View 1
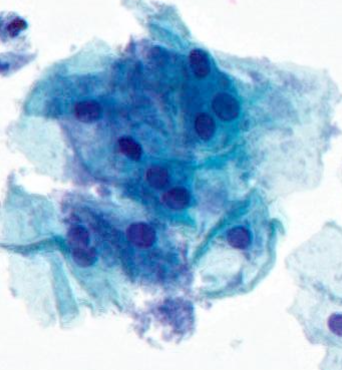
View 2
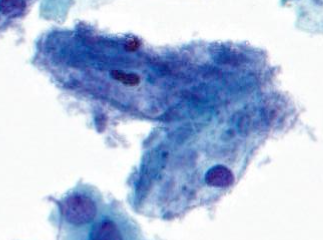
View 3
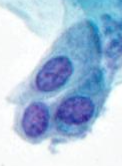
Papanicolaou-stained cervical cytology.
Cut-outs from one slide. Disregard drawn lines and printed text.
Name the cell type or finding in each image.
View 1: Gardnerella vaginalis (shift in flora suggestive of bacterial vaginosis)
View 2: Gardnerella vaginalis (shift in flora suggestive of bacterial vaginosis)
View 3: squamous metaplasia